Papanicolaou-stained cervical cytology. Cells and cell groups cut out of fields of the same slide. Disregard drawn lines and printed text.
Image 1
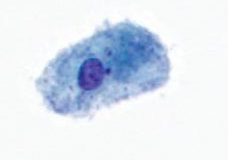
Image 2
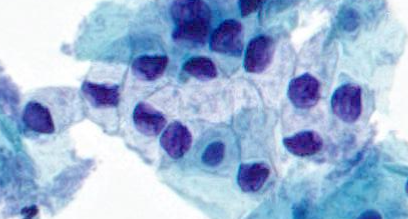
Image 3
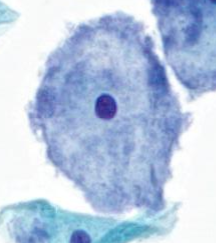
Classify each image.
Image 1: shift in flora suggestive of bacterial vaginosis
Image 2: endocervical glandular cell(s)
Image 3: shift in flora suggestive of bacterial vaginosis